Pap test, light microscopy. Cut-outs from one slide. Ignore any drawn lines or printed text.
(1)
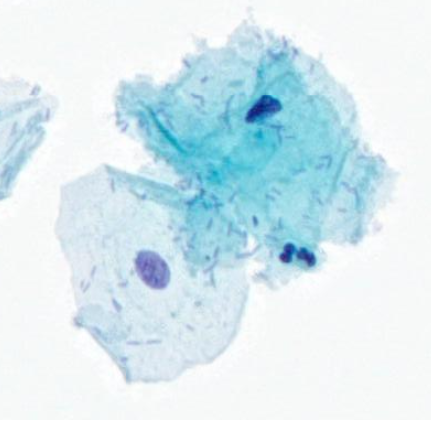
{"finding": "intermediate squamous cell(s)", "category": "normal cellular component"}
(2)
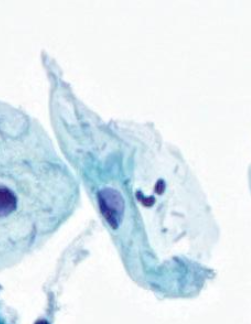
{"finding": "intermediate squamous cell(s)", "category": "normal cellular component"}
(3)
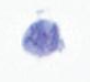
{"finding": "lymphocyte(s)"}
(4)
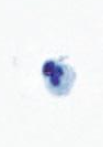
{"finding": "neutrophil(s)"}
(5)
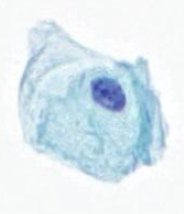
{"finding": "intermediate squamous cell(s)", "category": "normal cellular component"}
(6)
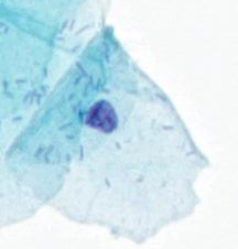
{"finding": "intermediate squamous cell(s)", "category": "normal cellular component"}
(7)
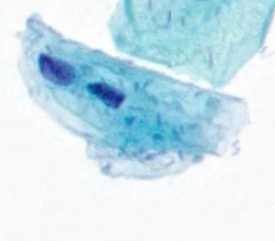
{"finding": "intermediate squamous cell(s)", "category": "normal cellular component"}
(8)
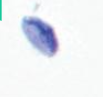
{"finding": "lymphocyte(s)"}